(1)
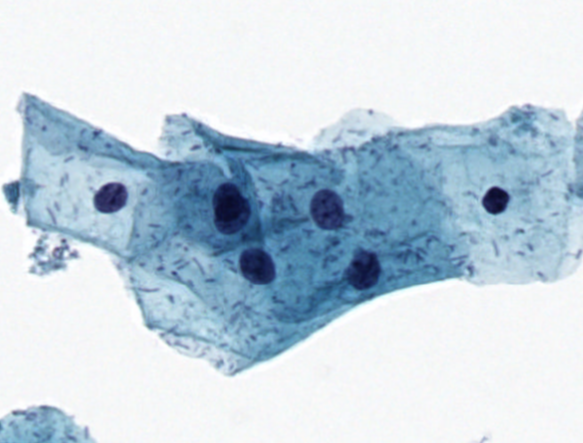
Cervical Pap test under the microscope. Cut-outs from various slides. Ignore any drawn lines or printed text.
Finding: intermediate squamous cell(s)
Category: normal cellular component
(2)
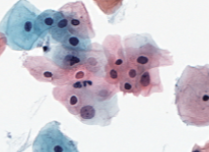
Finding: LSIL
Category: epithelial cell abnormality, squamous
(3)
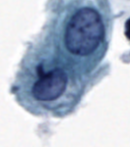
Finding: parabasal cell(s)
Category: normal cellular component
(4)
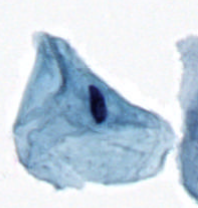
Finding: intermediate squamous cell(s)
Category: normal cellular component
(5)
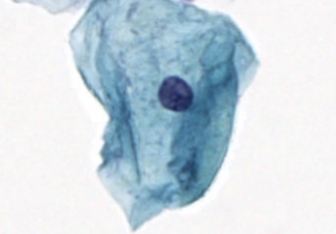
Finding: intermediate squamous cell(s)
Category: normal cellular component
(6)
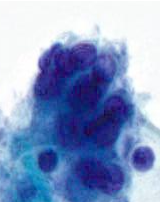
Finding: endocervical glandular cell(s)
Category: normal cellular component
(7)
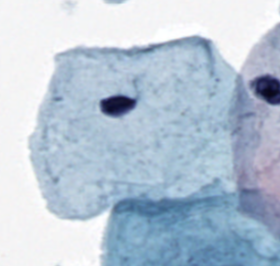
Finding: superficial squamous cell(s)
Category: normal cellular component
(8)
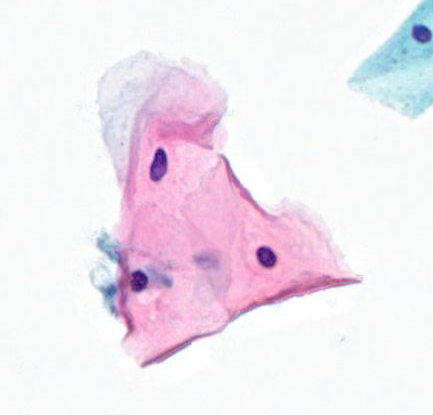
Finding: superficial squamous cell(s)
Category: normal cellular component